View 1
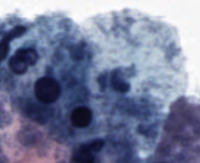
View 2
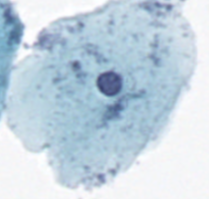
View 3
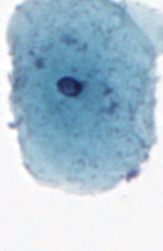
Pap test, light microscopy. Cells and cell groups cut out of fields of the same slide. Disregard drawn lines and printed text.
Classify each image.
View 1: shift in flora suggestive of bacterial vaginosis
View 2: intermediate squamous cell(s)
View 3: superficial squamous cell(s)